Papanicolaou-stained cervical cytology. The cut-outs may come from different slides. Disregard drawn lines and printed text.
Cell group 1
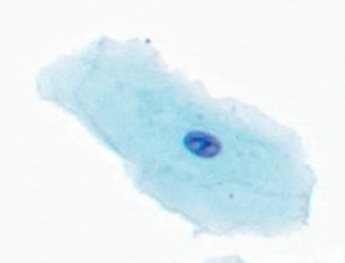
Intermediate squamous cell(s). Category: normal cellular component.
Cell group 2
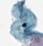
The finding here is superficial squamous cell(s).
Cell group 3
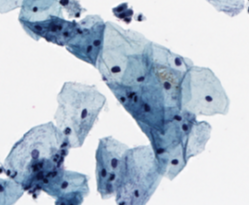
Interpretation: intermediate squamous cell(s).